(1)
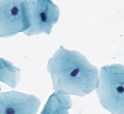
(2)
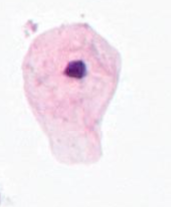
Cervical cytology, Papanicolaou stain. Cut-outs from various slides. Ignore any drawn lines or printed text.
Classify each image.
Image 1: intermediate squamous cell(s)
Image 2: superficial squamous cell(s)